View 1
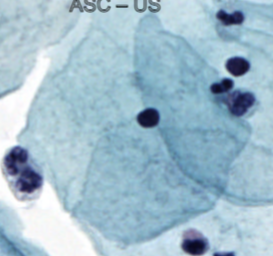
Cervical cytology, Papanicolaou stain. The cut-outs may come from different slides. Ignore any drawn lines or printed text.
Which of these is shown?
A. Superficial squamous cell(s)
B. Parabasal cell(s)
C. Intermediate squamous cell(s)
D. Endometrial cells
A. Superficial squamous cell(s)
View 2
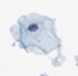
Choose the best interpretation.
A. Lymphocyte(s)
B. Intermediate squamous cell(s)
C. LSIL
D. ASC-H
B. Intermediate squamous cell(s)
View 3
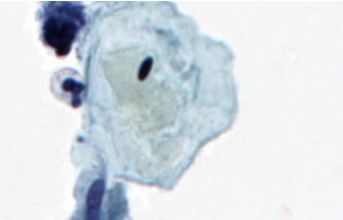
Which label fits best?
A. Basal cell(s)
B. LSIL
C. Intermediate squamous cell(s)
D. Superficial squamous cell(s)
D. Superficial squamous cell(s)